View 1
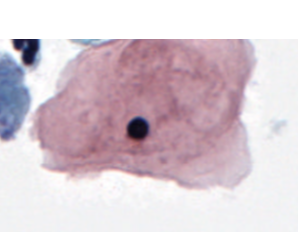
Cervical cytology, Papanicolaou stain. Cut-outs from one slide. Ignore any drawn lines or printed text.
{"finding": "superficial squamous cell(s)", "category": "normal cellular component"}
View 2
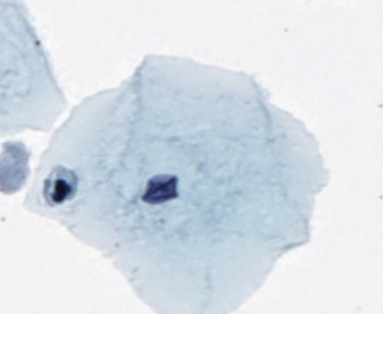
{"finding": "intermediate squamous cell(s)", "category": "normal cellular component"}